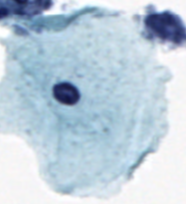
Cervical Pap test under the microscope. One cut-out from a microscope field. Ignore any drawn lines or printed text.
Superficial squamous cell(s). Category: normal cellular component.